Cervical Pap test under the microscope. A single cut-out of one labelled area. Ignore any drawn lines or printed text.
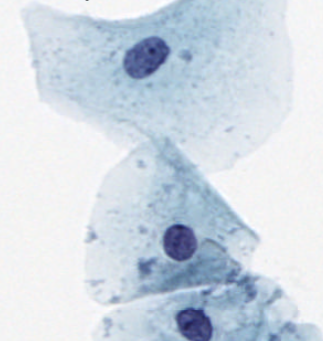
{"finding": "intermediate squamous cell(s)", "category": "normal cellular component"}